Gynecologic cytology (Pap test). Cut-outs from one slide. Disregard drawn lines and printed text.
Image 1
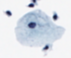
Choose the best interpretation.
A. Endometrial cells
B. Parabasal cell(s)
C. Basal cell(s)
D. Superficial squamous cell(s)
D. Superficial squamous cell(s)
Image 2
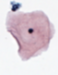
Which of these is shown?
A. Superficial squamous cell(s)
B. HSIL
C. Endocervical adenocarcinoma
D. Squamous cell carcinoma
A. Superficial squamous cell(s)